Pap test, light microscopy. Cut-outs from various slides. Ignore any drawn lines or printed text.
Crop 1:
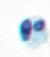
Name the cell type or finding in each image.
This shows neutrophil(s).
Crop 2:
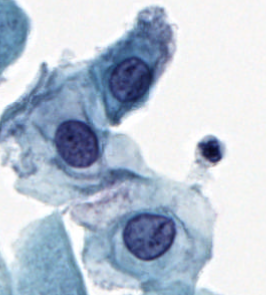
Interpretation: LSIL.